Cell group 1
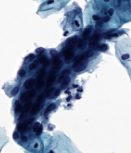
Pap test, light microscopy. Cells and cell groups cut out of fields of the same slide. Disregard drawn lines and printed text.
HSIL. Category: epithelial cell abnormality, squamous.
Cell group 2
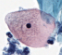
Seen here: superficial squamous cell(s) (category: normal cellular component).
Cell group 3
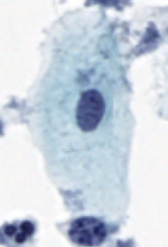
Intermediate squamous cell(s). Category: normal cellular component.